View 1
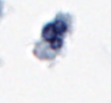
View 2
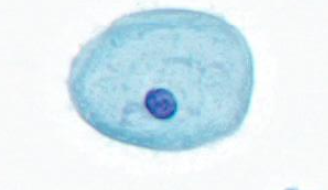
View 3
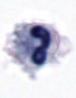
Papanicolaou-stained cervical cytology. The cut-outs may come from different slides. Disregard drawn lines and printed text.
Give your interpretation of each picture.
View 1: polymorphonuclear neutrophil(s)
View 2: intermediate squamous cell(s)
View 3: polymorphonuclear neutrophil(s)